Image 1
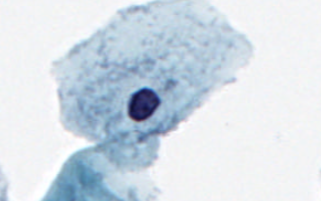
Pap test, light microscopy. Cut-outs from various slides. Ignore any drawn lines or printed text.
Finding: intermediate squamous cell(s)
Category: normal cellular component
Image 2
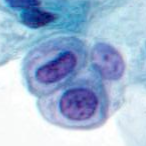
Finding: ASC-H
Category: epithelial cell abnormality, squamous
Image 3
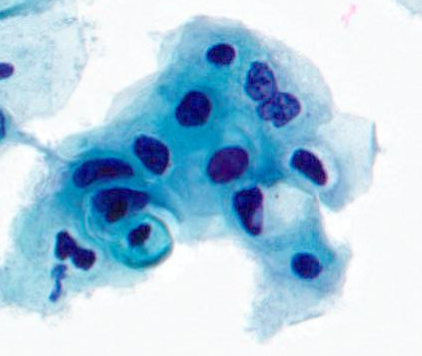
Finding: LSIL
Category: epithelial cell abnormality, squamous
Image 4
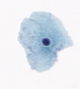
Finding: superficial squamous cell(s)
Category: normal cellular component
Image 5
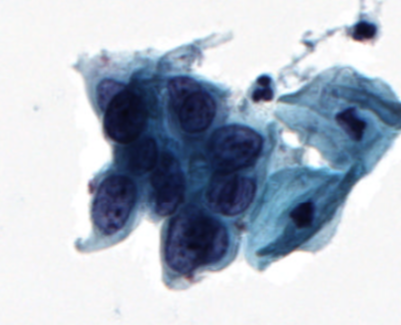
Finding: high-grade squamous intraepithelial lesion (HSIL)
Category: epithelial cell abnormality, squamous